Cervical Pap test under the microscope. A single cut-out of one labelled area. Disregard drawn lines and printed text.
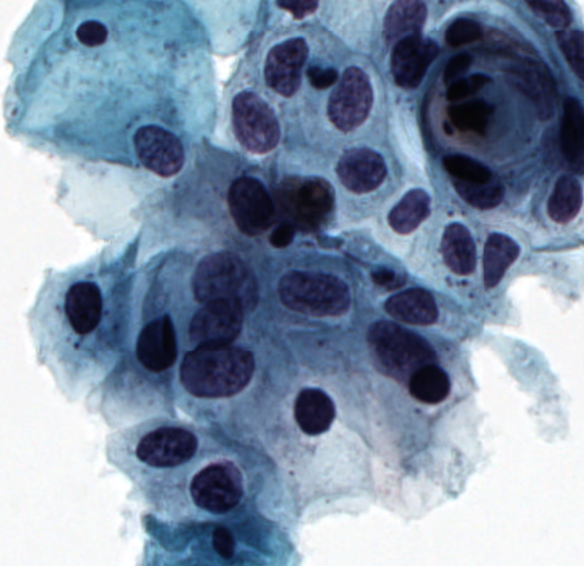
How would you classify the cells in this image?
HSIL.